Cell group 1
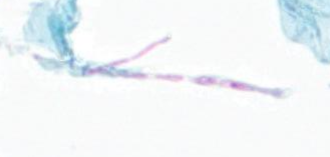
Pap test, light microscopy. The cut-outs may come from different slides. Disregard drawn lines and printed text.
Candida spp. Category: organism.
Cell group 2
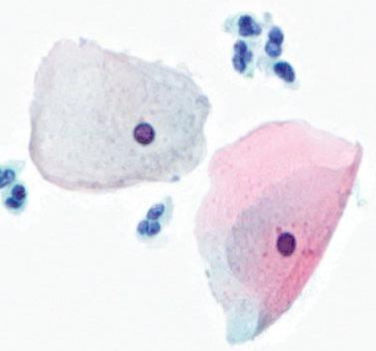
Superficial squamous cell(s). Category: normal cellular component.
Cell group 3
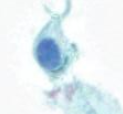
The finding here is squamous metaplasia.
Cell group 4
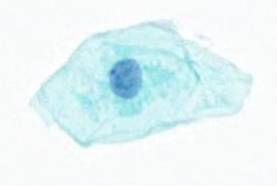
Seen here: intermediate squamous cell(s) (category: normal cellular component).
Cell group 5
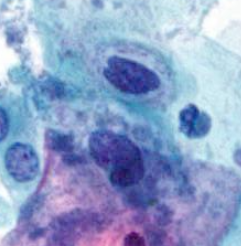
Seen here: LSIL (category: epithelial cell abnormality, squamous).
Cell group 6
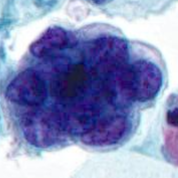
This shows HSIL.